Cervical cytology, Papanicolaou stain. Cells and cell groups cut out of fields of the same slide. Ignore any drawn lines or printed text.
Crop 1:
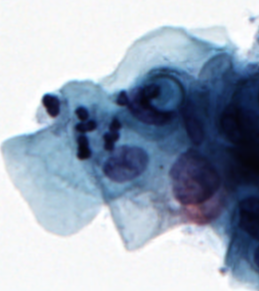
{"finding": "ASC-US", "category": "epithelial cell abnormality, squamous"}
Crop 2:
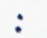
{"finding": "neutrophil(s)"}
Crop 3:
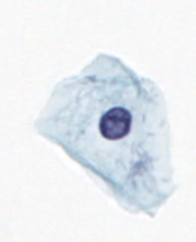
{"finding": "intermediate squamous cell(s)", "category": "normal cellular component"}
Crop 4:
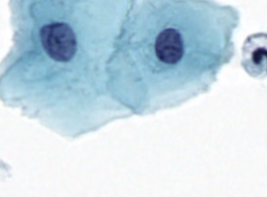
{"finding": "intermediate squamous cell(s)", "category": "normal cellular component"}
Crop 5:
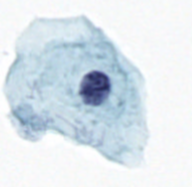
{"finding": "intermediate squamous cell(s)", "category": "normal cellular component"}
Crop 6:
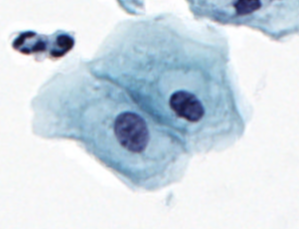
{"finding": "intermediate squamous cell(s)", "category": "normal cellular component"}
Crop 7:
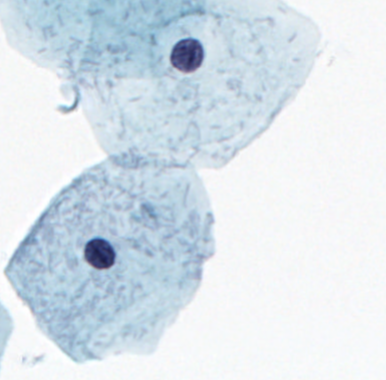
{"finding": "intermediate squamous cell(s)", "category": "normal cellular component"}
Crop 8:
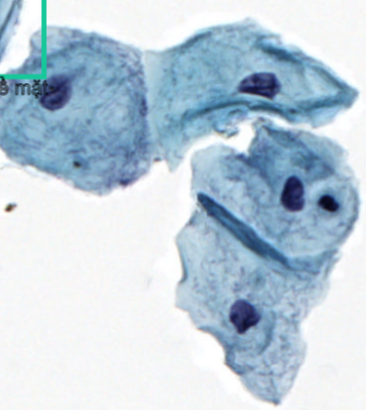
{"finding": "intermediate squamous cell(s)", "category": "normal cellular component"}